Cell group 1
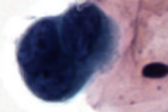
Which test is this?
Papanicolaou-stained cervical cytology.
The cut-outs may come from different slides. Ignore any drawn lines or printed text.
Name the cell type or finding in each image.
The finding here is atypical glandular cells, favor neoplastic.
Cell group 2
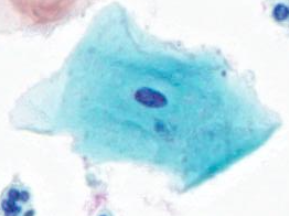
Superficial squamous cell(s). Category: normal cellular component.
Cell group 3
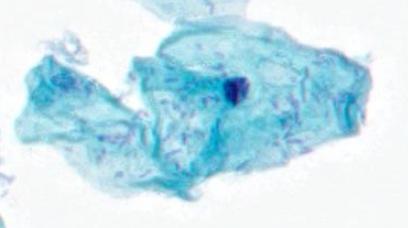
This shows intermediate squamous cell(s).
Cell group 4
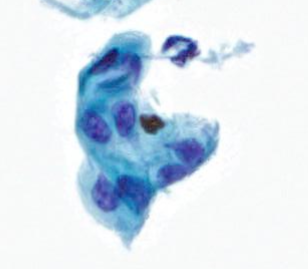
Atypical squamous cells, cannot exclude HSIL (ASC-H).
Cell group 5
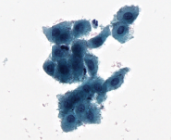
This shows squamous metaplasia.